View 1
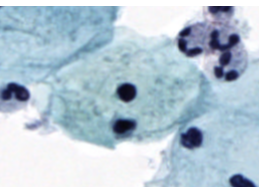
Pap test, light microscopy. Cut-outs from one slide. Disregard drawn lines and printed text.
Finding: superficial squamous cell(s)
Category: normal cellular component
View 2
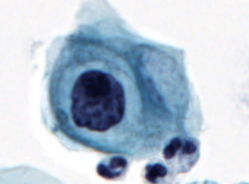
Finding: LSIL
Category: epithelial cell abnormality, squamous
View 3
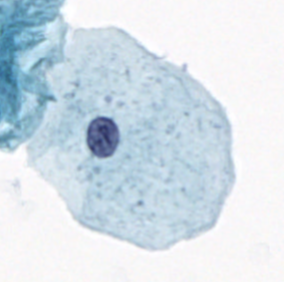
Finding: intermediate squamous cell(s)
Category: normal cellular component
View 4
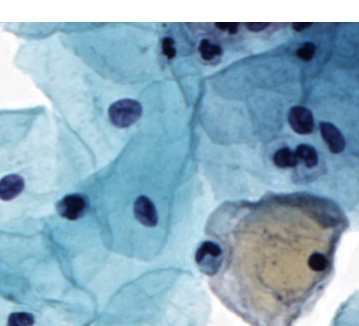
Finding: intermediate squamous cell(s)
Category: normal cellular component
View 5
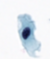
Finding: ASC-US
Category: epithelial cell abnormality, squamous
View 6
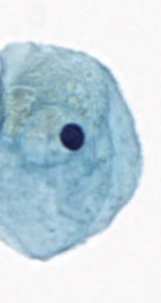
Finding: intermediate squamous cell(s)
Category: normal cellular component